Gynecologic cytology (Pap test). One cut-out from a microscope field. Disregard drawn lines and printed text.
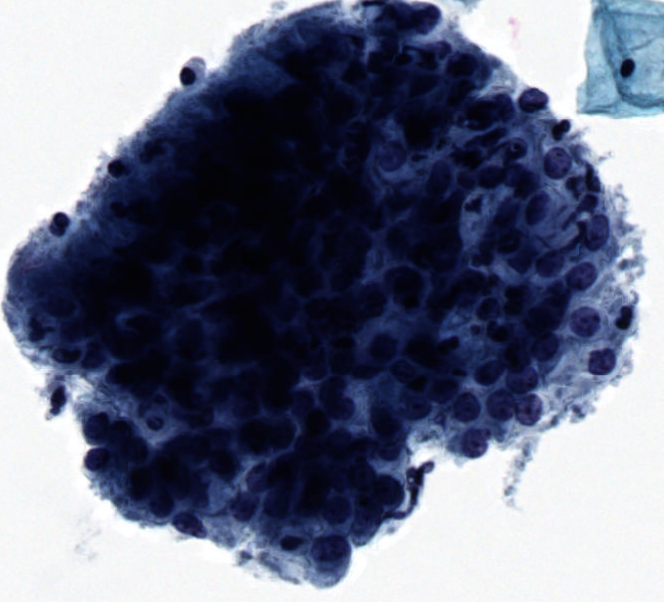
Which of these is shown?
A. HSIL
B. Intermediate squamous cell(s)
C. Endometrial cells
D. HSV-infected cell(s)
A. HSIL